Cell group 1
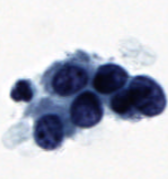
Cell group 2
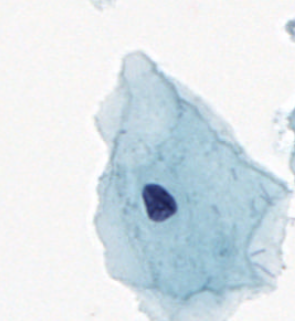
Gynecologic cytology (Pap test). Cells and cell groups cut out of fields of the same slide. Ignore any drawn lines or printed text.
Cell group 1: squamous metaplasia
Cell group 2: intermediate squamous cell(s)